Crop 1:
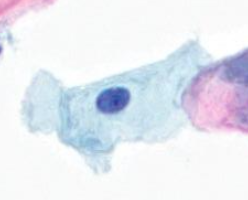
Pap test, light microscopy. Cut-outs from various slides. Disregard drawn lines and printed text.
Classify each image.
This shows intermediate squamous cell(s).
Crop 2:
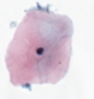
Seen here: superficial squamous cell(s) (category: normal cellular component).
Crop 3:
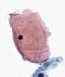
The finding here is superficial squamous cell(s).
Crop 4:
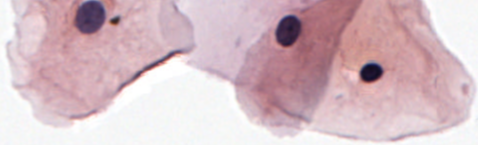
Seen here: superficial squamous cell(s) (category: normal cellular component).